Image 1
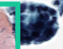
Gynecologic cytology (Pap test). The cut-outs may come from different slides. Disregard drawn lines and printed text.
Read as endocervical glandular cell(s).
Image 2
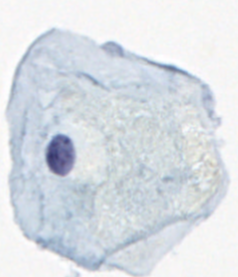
Intermediate squamous cell(s). Category: normal cellular component.
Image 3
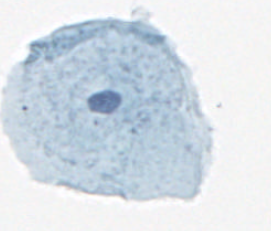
Superficial squamous cell(s). Category: normal cellular component.
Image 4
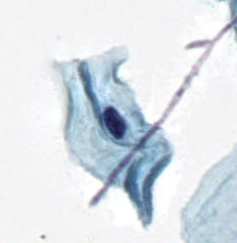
Fungal organisms morphologically consistent with Candida spp. Category: organism.